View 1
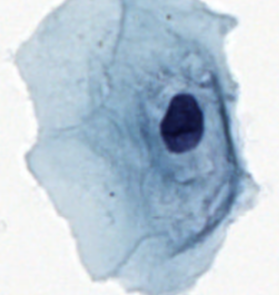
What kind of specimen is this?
Papanicolaou-stained cervical cytology.
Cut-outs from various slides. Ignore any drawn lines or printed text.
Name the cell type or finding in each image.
This shows intermediate squamous cell(s).
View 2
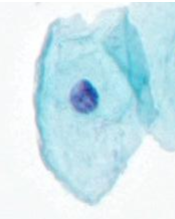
Intermediate squamous cell(s).
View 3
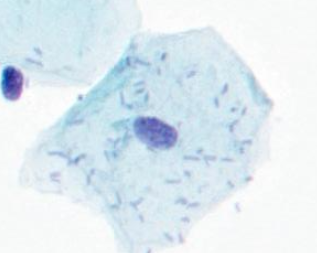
Interpretation: intermediate squamous cell(s).
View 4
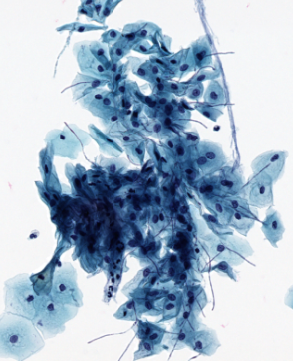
This shows Candida spp.
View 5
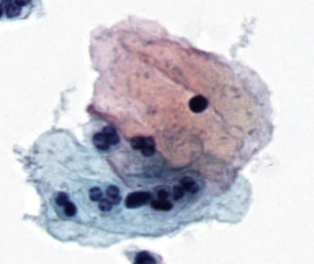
This shows superficial squamous cell(s).